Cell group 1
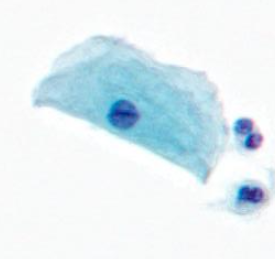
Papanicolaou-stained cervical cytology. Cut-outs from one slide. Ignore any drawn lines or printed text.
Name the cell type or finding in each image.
The finding here is intermediate squamous cell(s).
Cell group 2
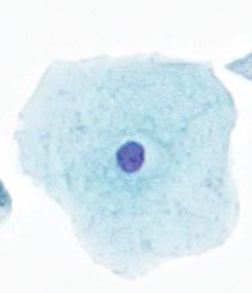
The finding here is intermediate squamous cell(s).
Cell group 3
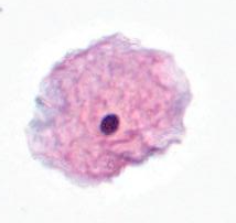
Interpretation: superficial squamous cell(s).
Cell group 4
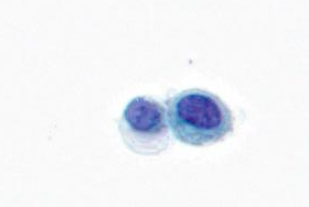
HSIL. Category: epithelial cell abnormality, squamous.
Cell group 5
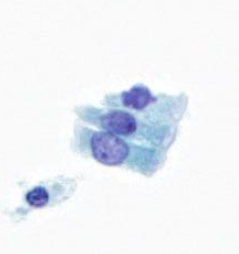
Interpretation: endocervical glandular cell(s).
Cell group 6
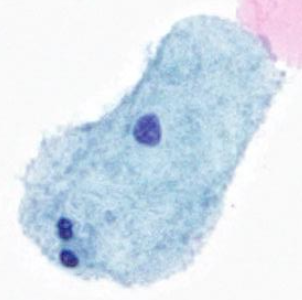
Seen here: intermediate squamous cell(s) (category: normal cellular component).
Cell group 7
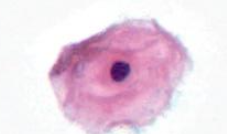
Superficial squamous cell(s). Category: normal cellular component.
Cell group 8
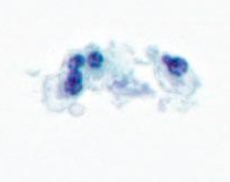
Read as neutrophil(s).